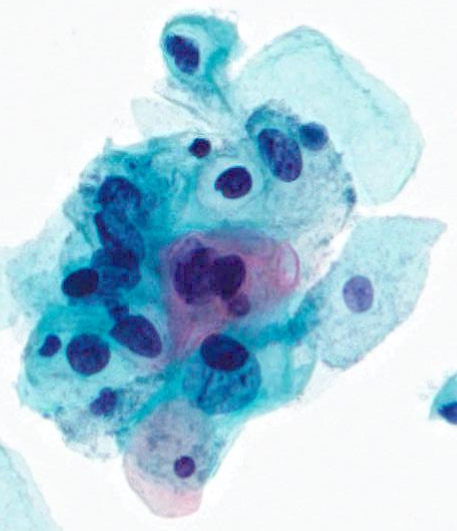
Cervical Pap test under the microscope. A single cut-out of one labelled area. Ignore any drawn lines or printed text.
LSIL.